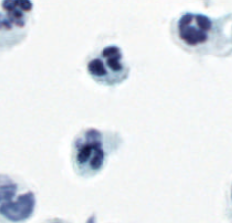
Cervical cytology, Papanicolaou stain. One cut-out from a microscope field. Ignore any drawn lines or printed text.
Finding: neutrophil(s)